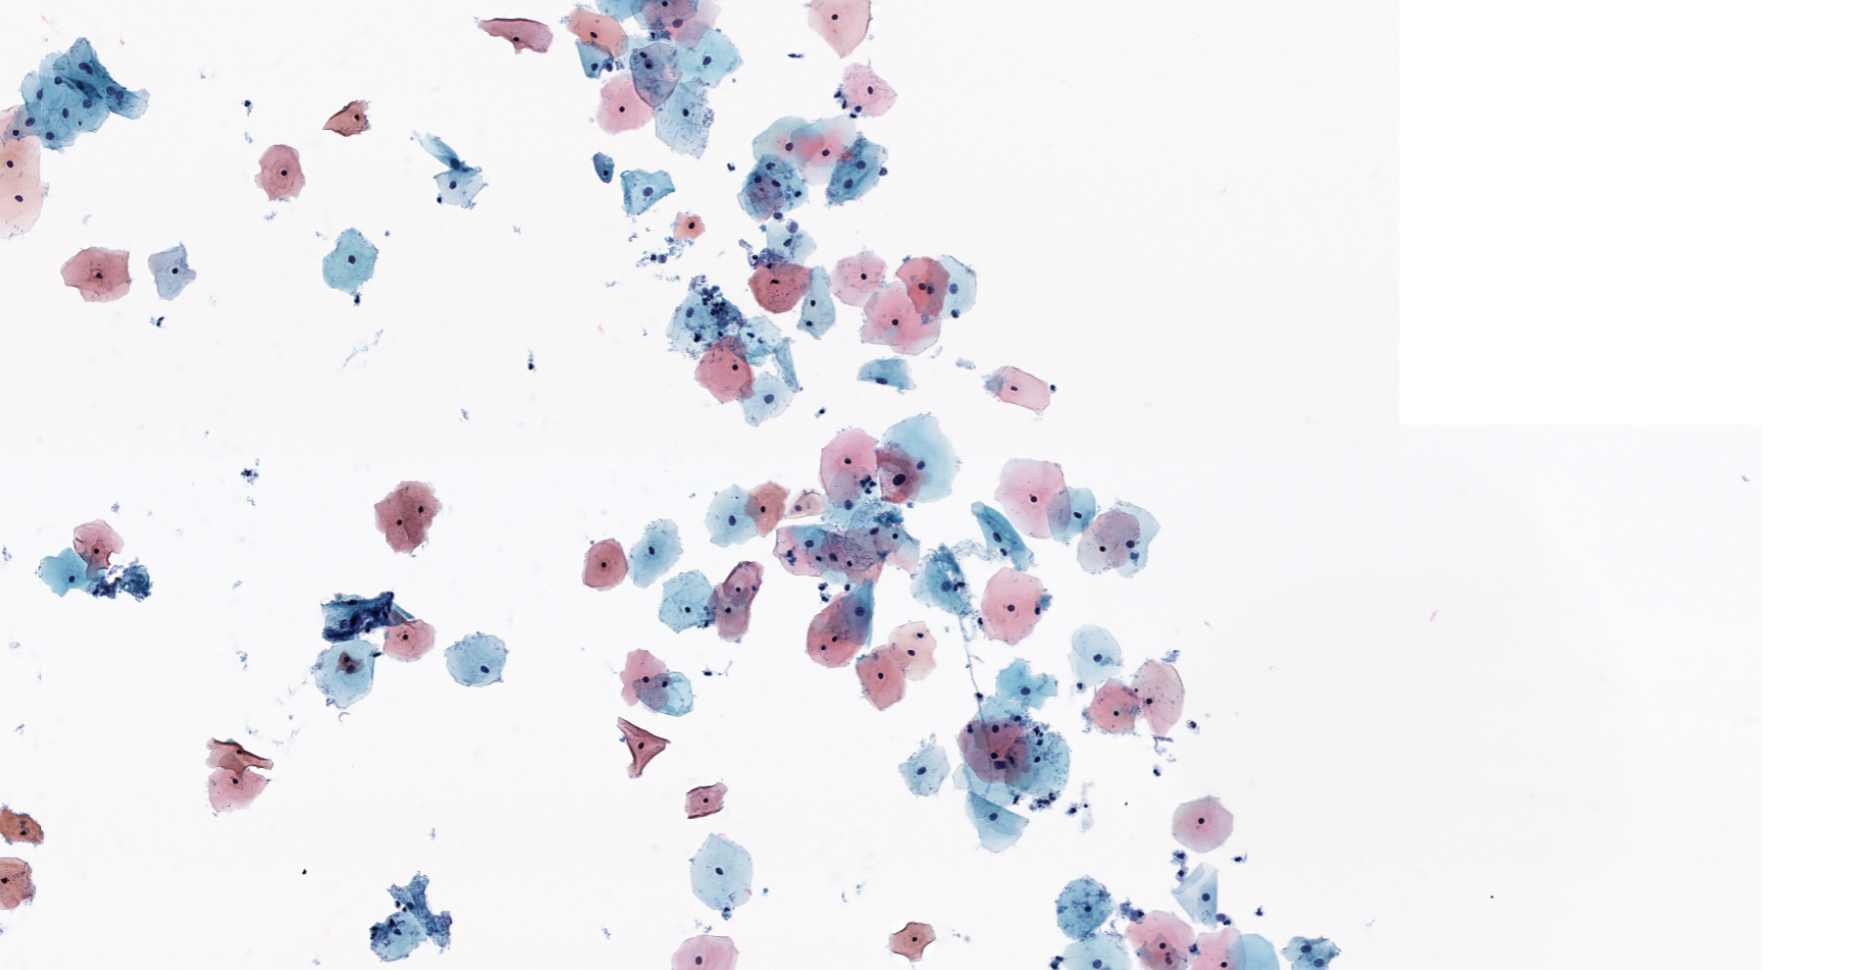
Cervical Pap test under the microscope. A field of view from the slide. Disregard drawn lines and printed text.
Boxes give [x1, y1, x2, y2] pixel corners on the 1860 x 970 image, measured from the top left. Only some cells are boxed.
- [839, 442, 927, 523]: LSIL